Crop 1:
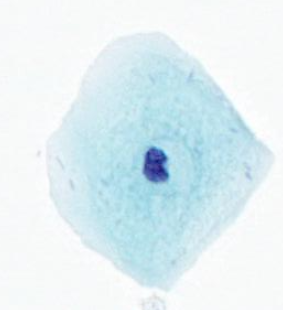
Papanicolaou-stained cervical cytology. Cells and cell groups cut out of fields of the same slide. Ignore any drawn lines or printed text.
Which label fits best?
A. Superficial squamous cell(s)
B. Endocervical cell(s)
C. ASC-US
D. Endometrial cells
A. Superficial squamous cell(s)
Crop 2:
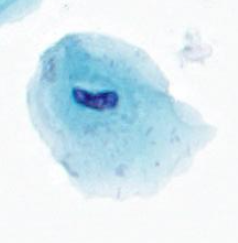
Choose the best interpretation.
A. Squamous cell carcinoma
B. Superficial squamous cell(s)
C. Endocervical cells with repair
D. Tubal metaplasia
B. Superficial squamous cell(s)